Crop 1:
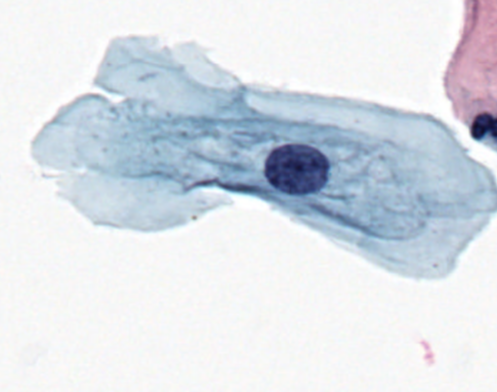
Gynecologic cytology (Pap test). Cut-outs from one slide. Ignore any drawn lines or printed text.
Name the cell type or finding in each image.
Intermediate squamous cell(s). Category: normal cellular component.
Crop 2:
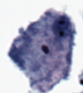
Seen here: shift in flora suggestive of bacterial vaginosis (category: organism).
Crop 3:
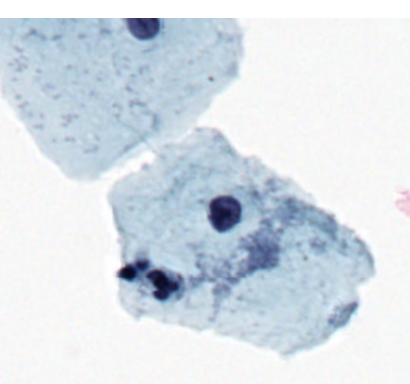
This shows intermediate squamous cell(s).
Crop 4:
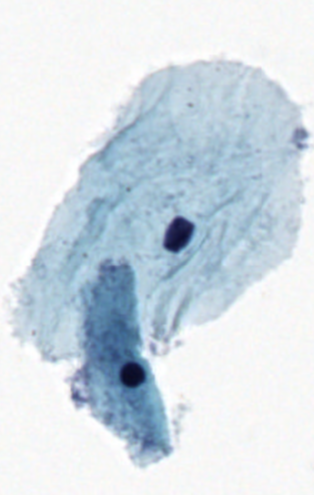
The finding here is superficial squamous cell(s).
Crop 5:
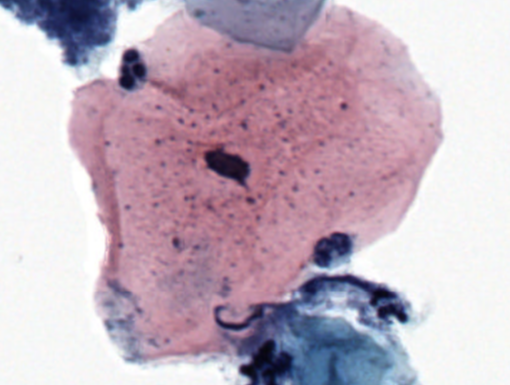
This shows superficial squamous cell(s).